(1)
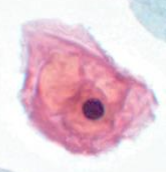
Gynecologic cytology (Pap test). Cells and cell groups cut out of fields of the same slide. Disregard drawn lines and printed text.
Interpretation: superficial squamous cell(s).
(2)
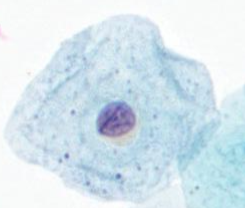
Interpretation: intermediate squamous cell(s).